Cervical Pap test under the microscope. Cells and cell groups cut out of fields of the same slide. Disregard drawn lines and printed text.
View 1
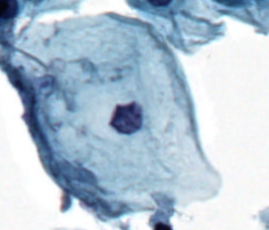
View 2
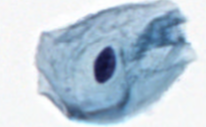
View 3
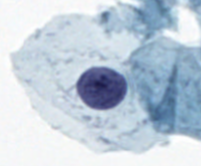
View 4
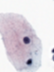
View 1: intermediate squamous cell(s)
View 2: intermediate squamous cell(s)
View 3: intermediate squamous cell(s)
View 4: superficial squamous cell(s)